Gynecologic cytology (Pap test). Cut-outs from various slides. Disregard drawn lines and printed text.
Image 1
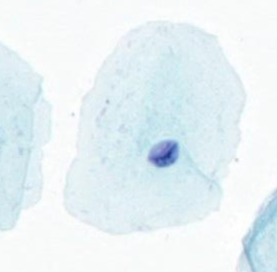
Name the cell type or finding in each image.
Intermediate squamous cell(s). Category: normal cellular component.
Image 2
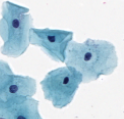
Intermediate squamous cell(s). Category: normal cellular component.
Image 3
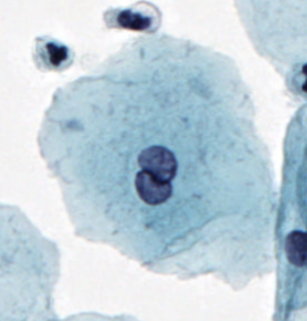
Seen here: intermediate squamous cell(s) (category: normal cellular component).
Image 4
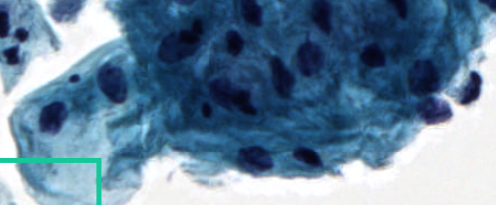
Intermediate squamous cell(s).
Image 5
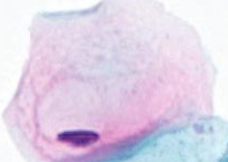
Seen here: superficial squamous cell(s) (category: normal cellular component).
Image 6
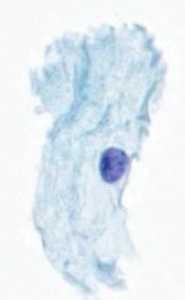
Interpretation: intermediate squamous cell(s).
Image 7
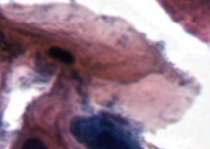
Read as superficial squamous cell(s).
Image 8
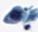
The finding here is atypical squamous cells, cannot exclude HSIL (ASC-H).